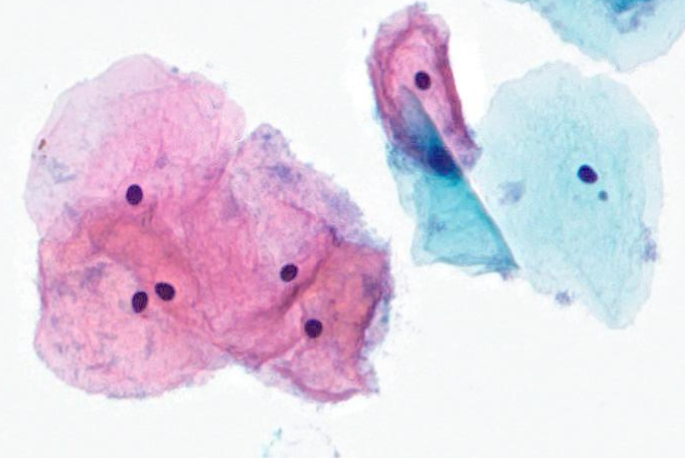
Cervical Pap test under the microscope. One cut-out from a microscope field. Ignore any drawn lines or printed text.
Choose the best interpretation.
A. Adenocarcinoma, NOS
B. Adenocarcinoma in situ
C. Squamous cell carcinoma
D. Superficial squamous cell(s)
D. Superficial squamous cell(s)